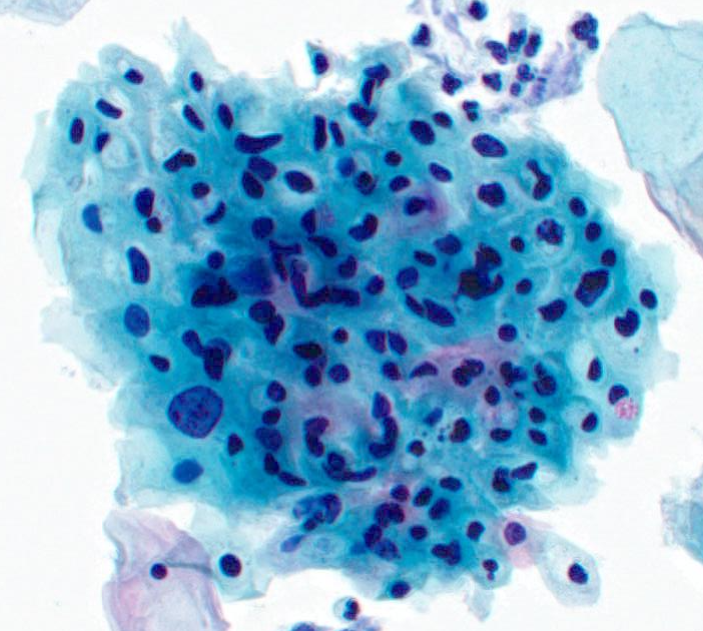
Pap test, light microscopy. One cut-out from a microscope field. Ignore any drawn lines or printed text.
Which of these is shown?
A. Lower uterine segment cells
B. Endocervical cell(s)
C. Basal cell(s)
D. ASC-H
D. ASC-H